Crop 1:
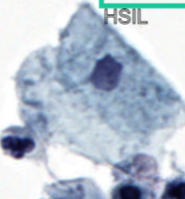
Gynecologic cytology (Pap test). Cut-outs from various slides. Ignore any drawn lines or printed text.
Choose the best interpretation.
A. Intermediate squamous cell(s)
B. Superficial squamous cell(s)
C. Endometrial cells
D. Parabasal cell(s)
A. Intermediate squamous cell(s)
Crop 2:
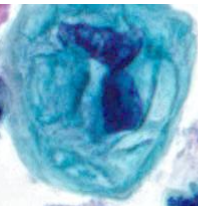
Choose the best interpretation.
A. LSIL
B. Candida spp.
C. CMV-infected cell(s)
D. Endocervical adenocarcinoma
A. LSIL